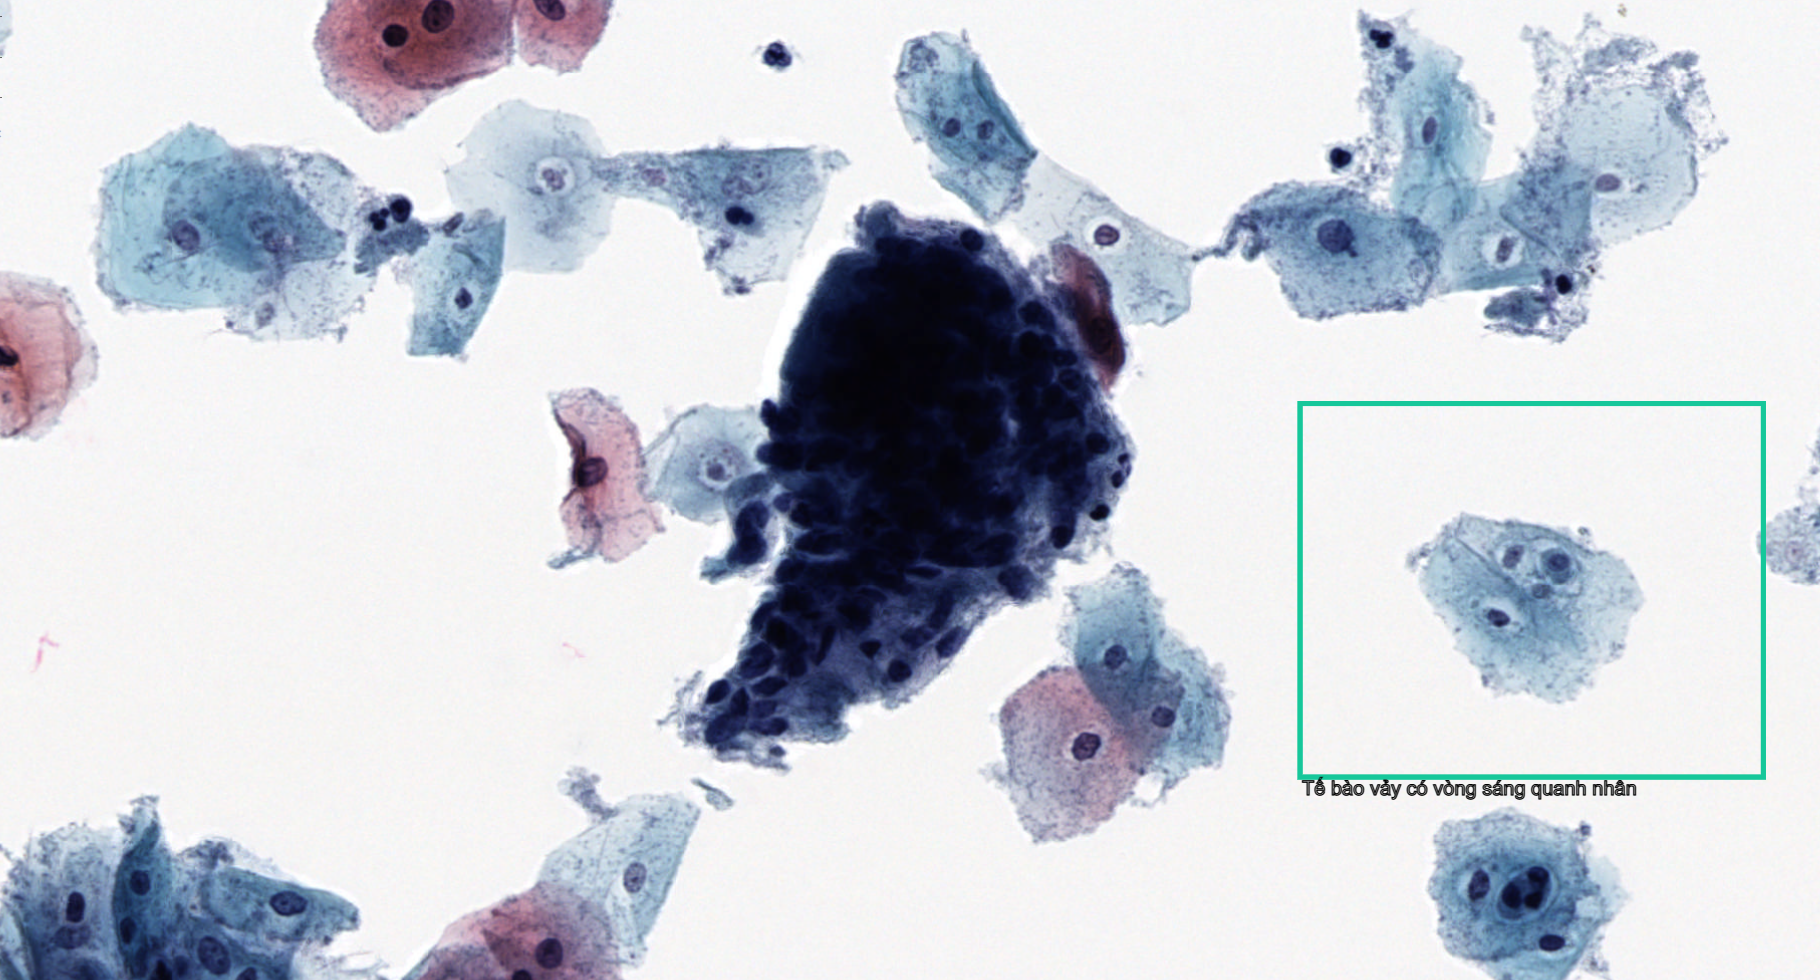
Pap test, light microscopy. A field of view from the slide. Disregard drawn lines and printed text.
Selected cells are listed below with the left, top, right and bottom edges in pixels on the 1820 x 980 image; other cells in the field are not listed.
- left=366, top=43, right=743, bottom=316: squamous cell(s) with a perinuclear halo
- left=1300, top=404, right=1763, bottom=777: squamous cell(s) with a perinuclear halo